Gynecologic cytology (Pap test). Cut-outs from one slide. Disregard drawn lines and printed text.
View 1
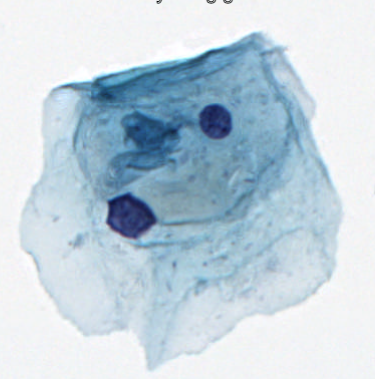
The finding here is intermediate squamous cell(s).
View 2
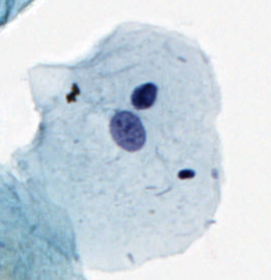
Intermediate squamous cell(s). Category: normal cellular component.
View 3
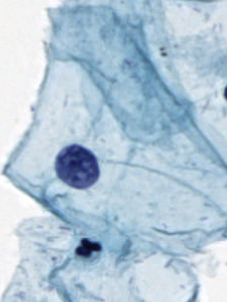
Seen here: intermediate squamous cell(s) (category: normal cellular component).
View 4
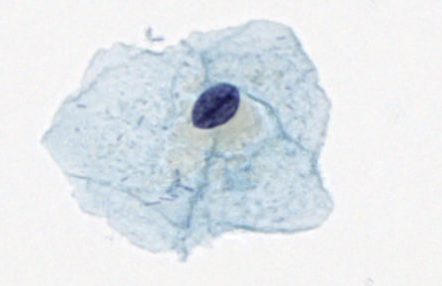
Seen here: intermediate squamous cell(s) (category: normal cellular component).
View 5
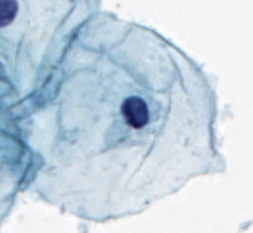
Seen here: intermediate squamous cell(s) (category: normal cellular component).
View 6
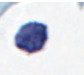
Interpretation: lymphocyte(s).
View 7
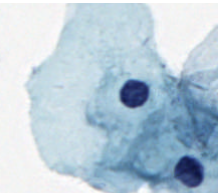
Interpretation: intermediate squamous cell(s).
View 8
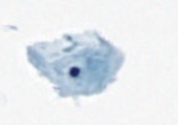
The finding here is intermediate squamous cell(s).